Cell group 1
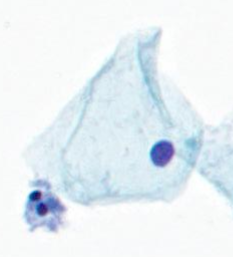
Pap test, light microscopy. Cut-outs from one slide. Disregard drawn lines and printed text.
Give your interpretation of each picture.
Read as intermediate squamous cell(s).
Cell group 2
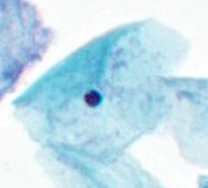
Interpretation: intermediate squamous cell(s).
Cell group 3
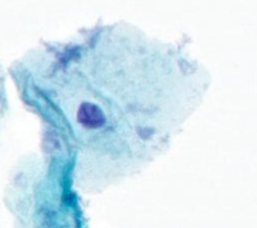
Seen here: intermediate squamous cell(s) (category: normal cellular component).
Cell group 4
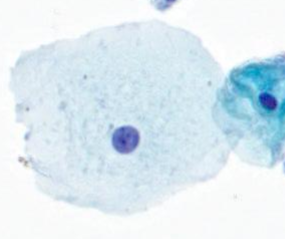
Interpretation: intermediate squamous cell(s).
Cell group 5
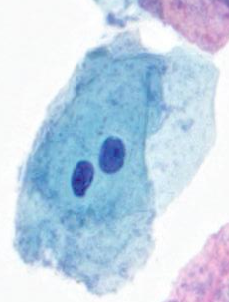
Read as intermediate squamous cell(s).
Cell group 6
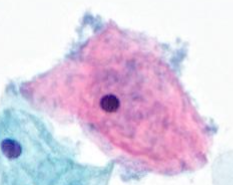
This shows Gardnerella vaginalis.
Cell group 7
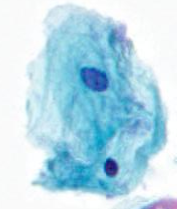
Seen here: intermediate squamous cell(s) (category: normal cellular component).
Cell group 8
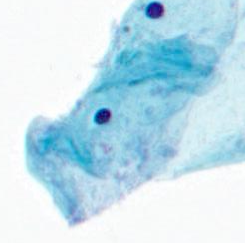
Intermediate squamous cell(s).